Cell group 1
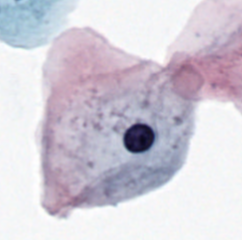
Papanicolaou-stained cervical cytology.
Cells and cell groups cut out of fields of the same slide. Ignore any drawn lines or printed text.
The finding here is intermediate squamous cell(s).
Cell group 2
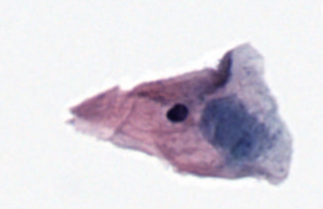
This shows superficial squamous cell(s).
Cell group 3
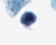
This shows squamous metaplasia.
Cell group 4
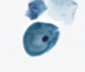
Interpretation: squamous metaplasia.
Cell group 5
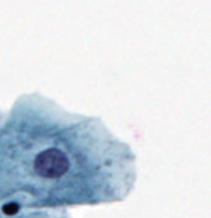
Intermediate squamous cell(s). Category: normal cellular component.